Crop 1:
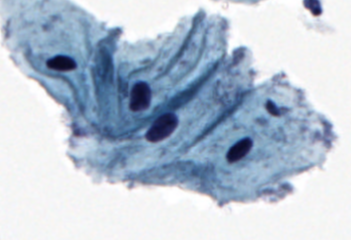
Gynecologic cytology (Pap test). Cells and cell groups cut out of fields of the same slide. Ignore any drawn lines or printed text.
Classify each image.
The finding here is intermediate squamous cell(s).
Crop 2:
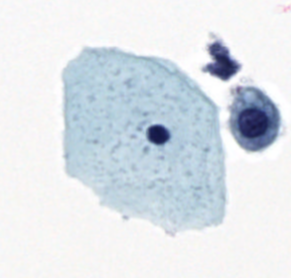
Read as superficial squamous cell(s).
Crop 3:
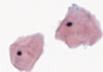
Read as superficial squamous cell(s).
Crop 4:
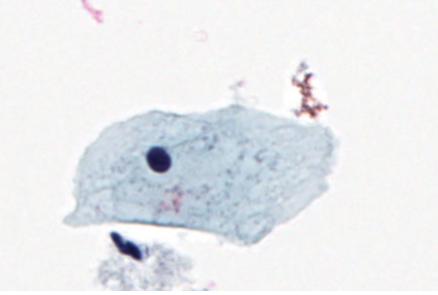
Seen here: superficial squamous cell(s) (category: normal cellular component).
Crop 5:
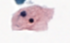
Interpretation: superficial squamous cell(s).
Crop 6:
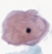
Read as superficial squamous cell(s).
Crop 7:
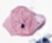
Seen here: superficial squamous cell(s) (category: normal cellular component).
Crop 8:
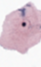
Seen here: superficial squamous cell(s) (category: normal cellular component).